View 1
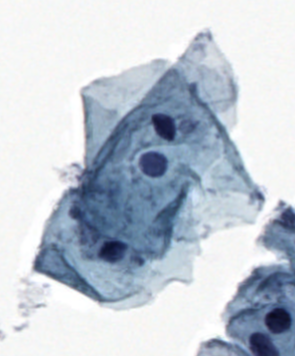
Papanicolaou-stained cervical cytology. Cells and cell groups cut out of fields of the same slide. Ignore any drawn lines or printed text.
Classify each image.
The finding here is intermediate squamous cell(s).
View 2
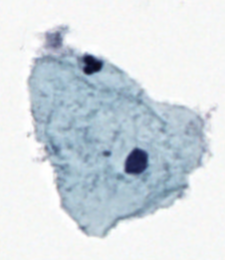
This shows intermediate squamous cell(s).
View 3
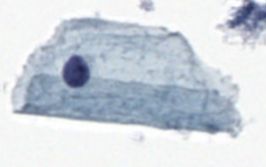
Intermediate squamous cell(s).
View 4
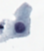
Read as ASC-US.
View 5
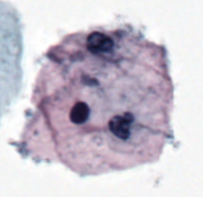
Superficial squamous cell(s). Category: normal cellular component.